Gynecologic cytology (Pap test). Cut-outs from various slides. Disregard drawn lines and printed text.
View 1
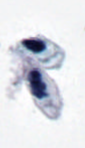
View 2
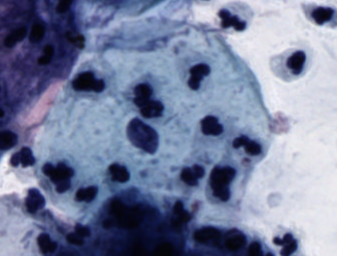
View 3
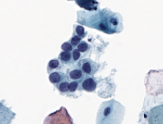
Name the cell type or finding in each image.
View 1: polymorphonuclear neutrophil(s)
View 2: intermediate squamous cell(s)
View 3: high-grade squamous intraepithelial lesion (HSIL)